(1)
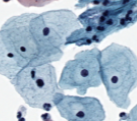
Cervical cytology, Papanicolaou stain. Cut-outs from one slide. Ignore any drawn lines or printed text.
This shows intermediate squamous cell(s).
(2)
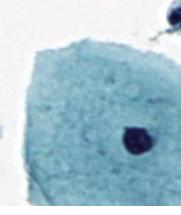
Read as intermediate squamous cell(s).